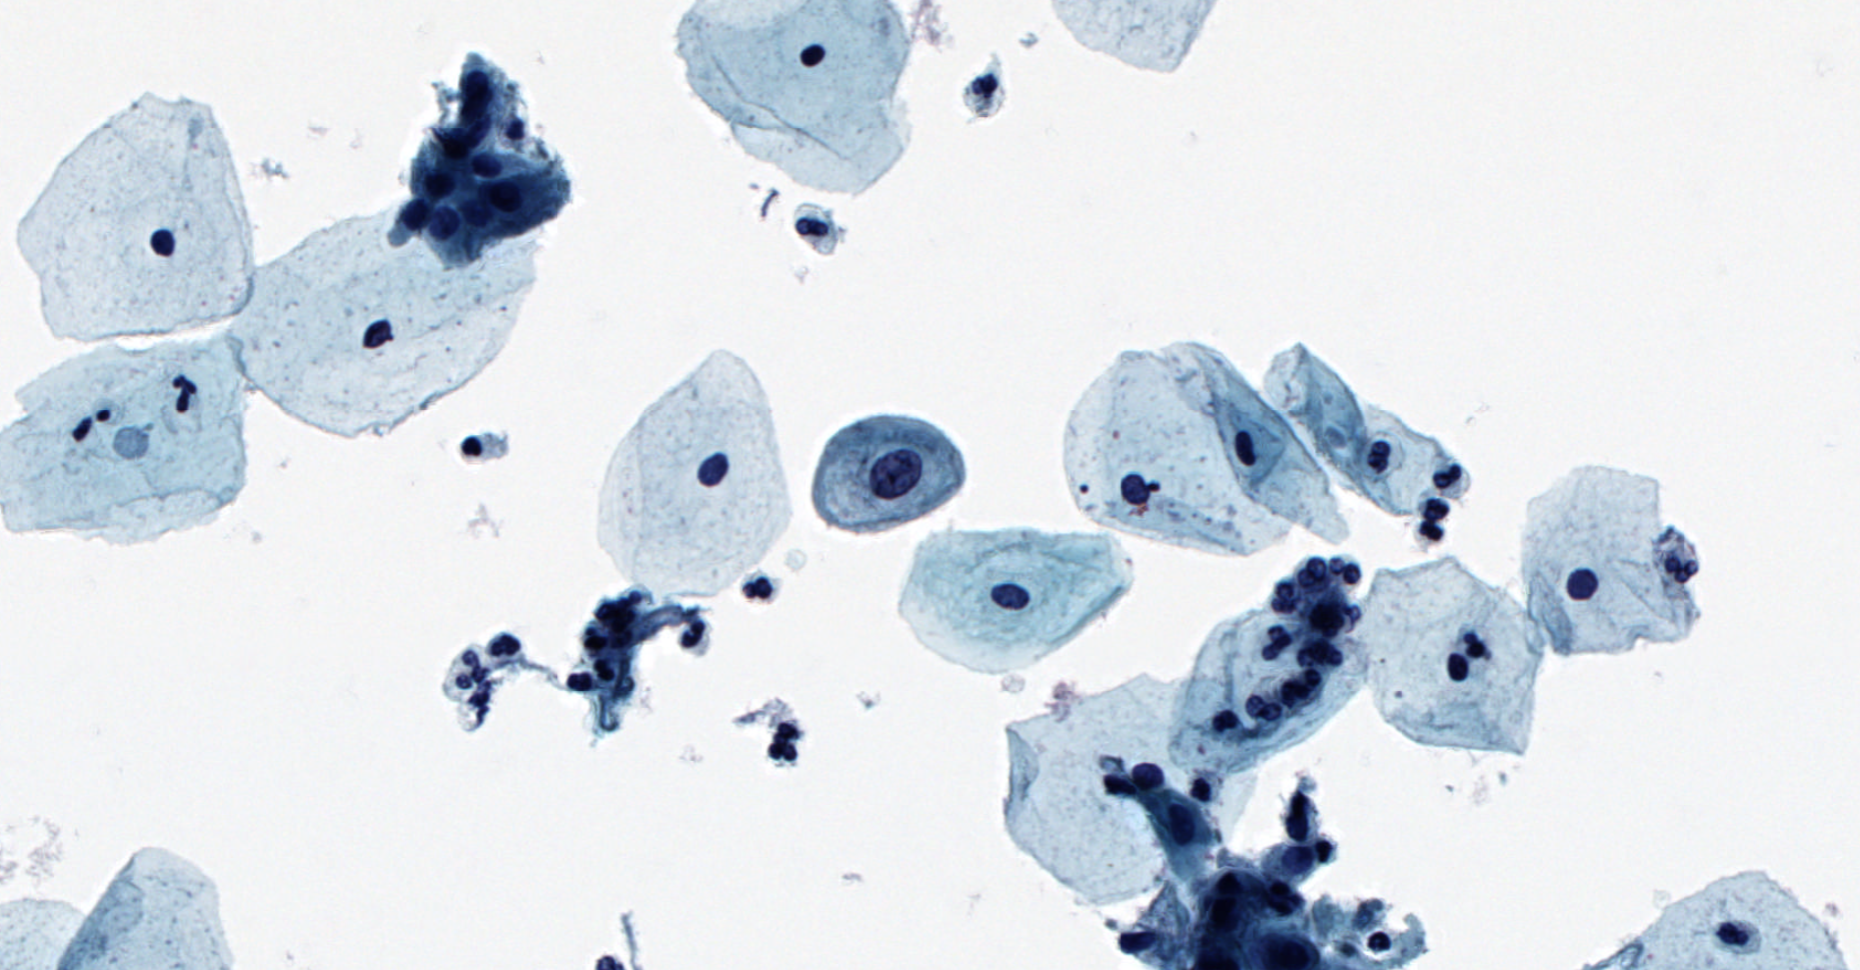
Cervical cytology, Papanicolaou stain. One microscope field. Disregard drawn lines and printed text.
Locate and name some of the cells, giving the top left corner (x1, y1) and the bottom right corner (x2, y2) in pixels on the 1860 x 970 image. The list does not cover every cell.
Superficial squamous cell(s) at x1=26, y1=130, x2=478, y2=506
Superficial squamous cell(s) at x1=555, y1=355, x2=791, y2=633
Superficial squamous cell(s) at x1=662, y1=3, x2=948, y2=206
Parabasal cell(s) at x1=806, y1=392, x2=992, y2=547
Neutrophil(s) at x1=962, y1=56, x2=1029, y2=128
Superficial squamous cell(s) at x1=1040, y1=324, x2=1687, y2=823
Neutrophil(s) at x1=1602, y1=864, x2=1860, y2=965